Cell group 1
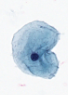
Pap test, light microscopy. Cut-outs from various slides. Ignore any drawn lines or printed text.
Finding: intermediate squamous cell(s)
Category: normal cellular component
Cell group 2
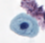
Finding: squamous metaplasia
Category: non-neoplastic finding
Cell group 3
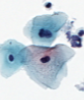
Finding: intermediate squamous cell(s)
Category: normal cellular component
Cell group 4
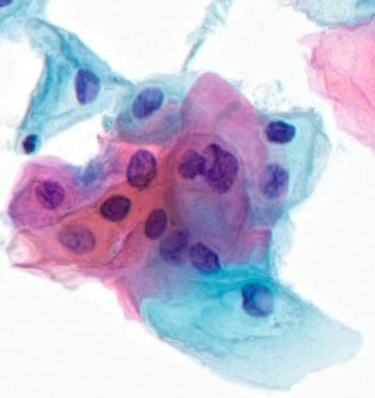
Finding: atypical squamous cells of undetermined significance (ASC-US)
Category: epithelial cell abnormality, squamous
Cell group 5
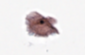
Finding: superficial squamous cell(s)
Category: normal cellular component
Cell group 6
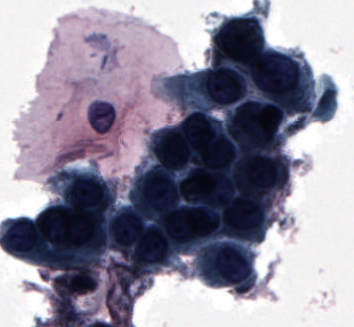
Finding: atypical glandular cells, NOS
Category: epithelial cell abnormality, glandular